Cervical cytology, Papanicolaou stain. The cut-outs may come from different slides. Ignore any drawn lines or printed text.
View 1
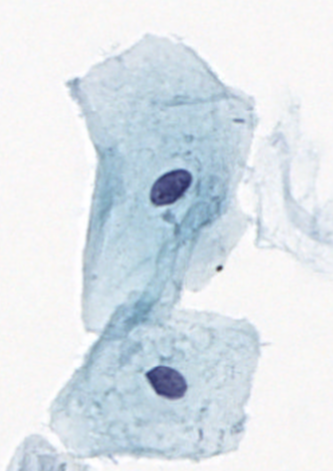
{"finding": "intermediate squamous cell(s)", "category": "normal cellular component"}
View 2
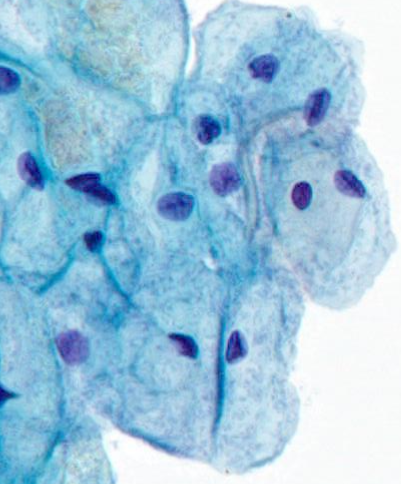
{"finding": "intermediate squamous cell(s)", "category": "normal cellular component"}
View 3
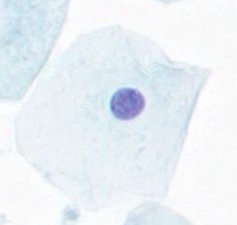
{"finding": "intermediate squamous cell(s)", "category": "normal cellular component"}
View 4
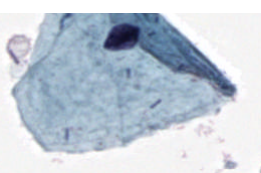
{"finding": "intermediate squamous cell(s)", "category": "normal cellular component"}
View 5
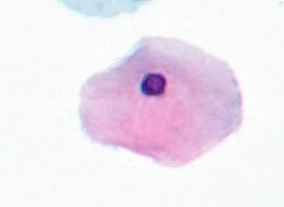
{"finding": "superficial squamous cell(s)", "category": "normal cellular component"}
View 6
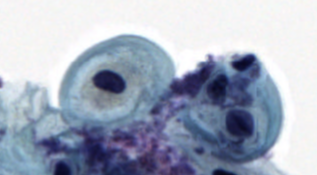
{"finding": "parabasal cell(s)", "category": "normal cellular component"}